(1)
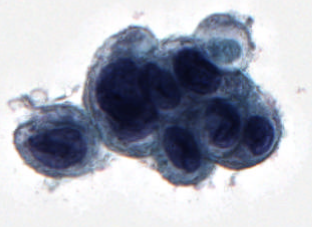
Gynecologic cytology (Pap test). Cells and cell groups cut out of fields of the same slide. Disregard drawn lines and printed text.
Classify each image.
The finding here is HSIL.
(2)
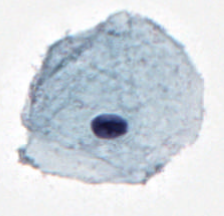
Interpretation: intermediate squamous cell(s).